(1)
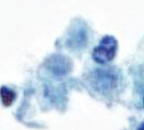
Papanicolaou-stained cervical cytology.
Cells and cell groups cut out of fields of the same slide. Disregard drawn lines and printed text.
{"finding": "Trichomonas vaginalis", "category": "organism"}
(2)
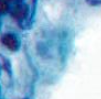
{"finding": "Trichomonas vaginalis", "category": "organism"}
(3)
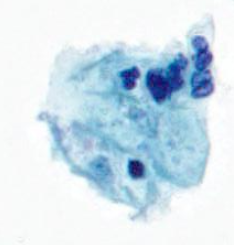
{"finding": "superficial squamous cell(s)", "category": "normal cellular component"}
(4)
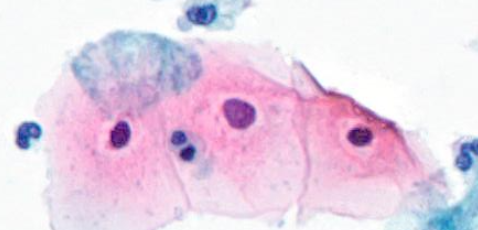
{"finding": "superficial squamous cell(s)", "category": "normal cellular component"}
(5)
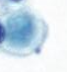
{"finding": "Trichomonas vaginalis", "category": "organism"}